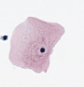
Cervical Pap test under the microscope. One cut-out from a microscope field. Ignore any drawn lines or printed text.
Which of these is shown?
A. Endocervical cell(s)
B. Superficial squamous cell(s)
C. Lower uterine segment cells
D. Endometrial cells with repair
B. Superficial squamous cell(s)